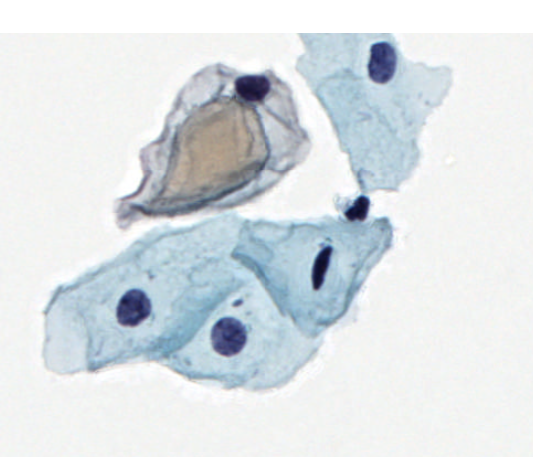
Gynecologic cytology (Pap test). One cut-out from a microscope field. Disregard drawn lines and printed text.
Intermediate squamous cell(s). Category: normal cellular component.